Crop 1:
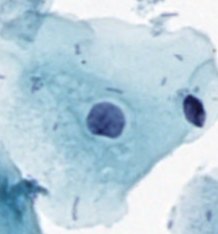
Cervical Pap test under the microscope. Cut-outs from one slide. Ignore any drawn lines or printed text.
{"finding": "intermediate squamous cell(s)", "category": "normal cellular component"}
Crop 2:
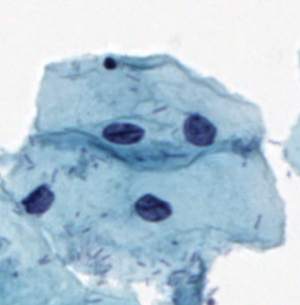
{"finding": "intermediate squamous cell(s)", "category": "normal cellular component"}
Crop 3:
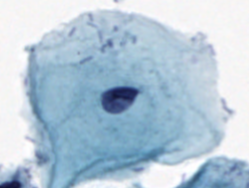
{"finding": "superficial squamous cell(s)", "category": "normal cellular component"}
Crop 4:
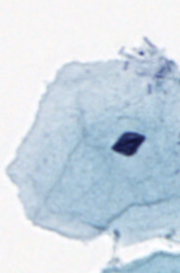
{"finding": "superficial squamous cell(s)", "category": "normal cellular component"}
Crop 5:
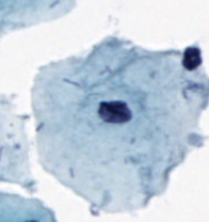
{"finding": "intermediate squamous cell(s)", "category": "normal cellular component"}
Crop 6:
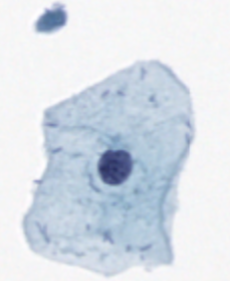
{"finding": "intermediate squamous cell(s)", "category": "normal cellular component"}